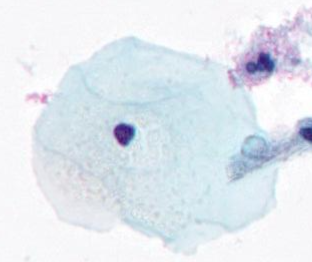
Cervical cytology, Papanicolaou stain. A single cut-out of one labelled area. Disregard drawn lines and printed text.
Seen here: superficial squamous cell(s) (category: normal cellular component).